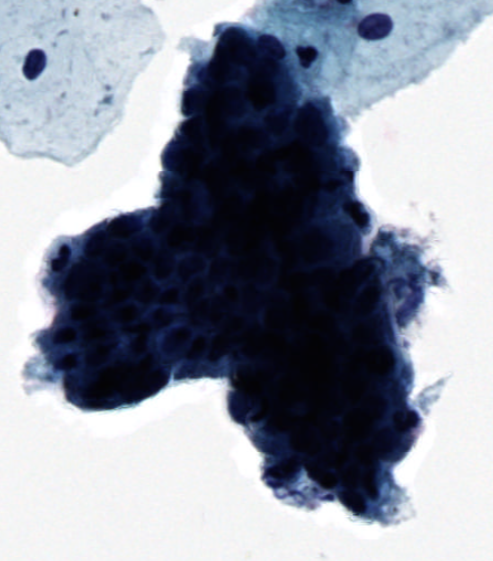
Cervical cytology, Papanicolaou stain.
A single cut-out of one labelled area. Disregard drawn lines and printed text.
Read as endometrial cells.